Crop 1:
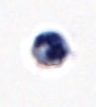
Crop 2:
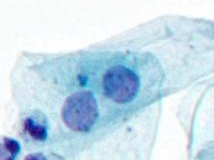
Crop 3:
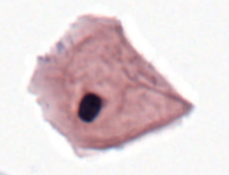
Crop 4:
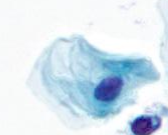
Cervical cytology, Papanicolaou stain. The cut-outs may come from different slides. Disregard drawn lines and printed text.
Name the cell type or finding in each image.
Crop 1: neutrophil(s)
Crop 2: intermediate squamous cell(s)
Crop 3: superficial squamous cell(s)
Crop 4: LSIL